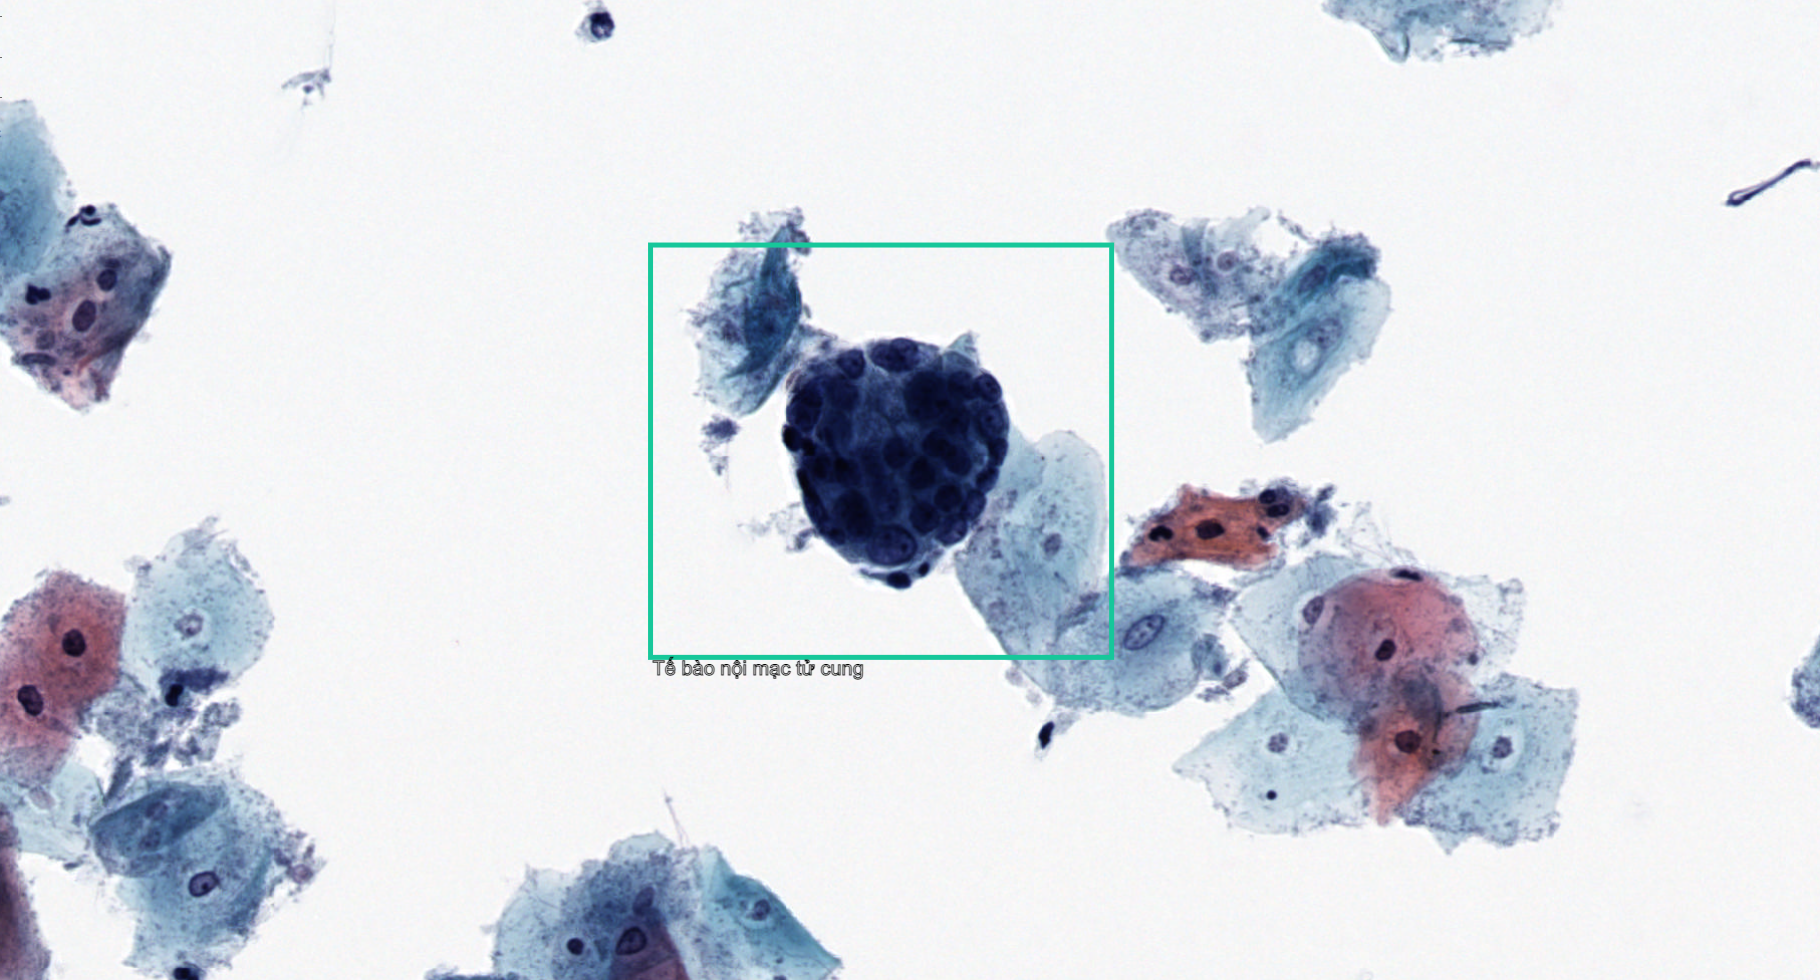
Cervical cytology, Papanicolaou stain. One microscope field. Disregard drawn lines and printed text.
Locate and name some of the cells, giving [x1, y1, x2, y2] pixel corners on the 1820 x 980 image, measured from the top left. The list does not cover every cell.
1. Endometrial cells: [651, 245, 1112, 657]
2. Trichomonas vaginalis: [1130, 584, 1311, 741]